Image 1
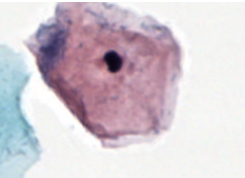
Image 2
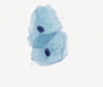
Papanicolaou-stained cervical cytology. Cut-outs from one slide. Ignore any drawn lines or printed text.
Image 1: superficial squamous cell(s)
Image 2: superficial squamous cell(s)